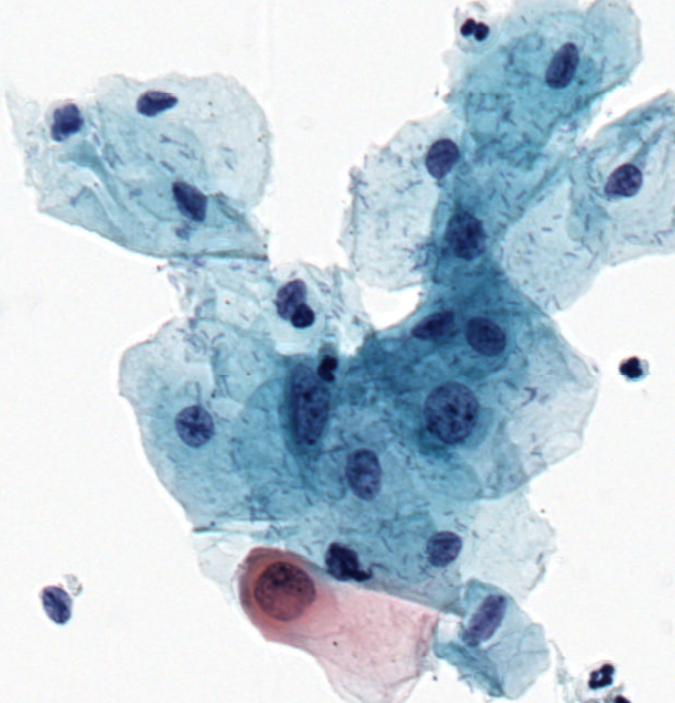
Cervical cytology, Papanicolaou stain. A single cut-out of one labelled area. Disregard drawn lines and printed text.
Read as LSIL.